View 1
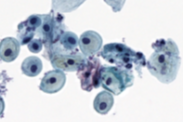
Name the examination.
Pap test, light microscopy.
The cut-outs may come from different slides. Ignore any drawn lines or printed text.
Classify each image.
Interpretation: parabasal cell(s).
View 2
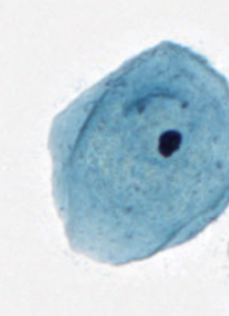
Superficial squamous cell(s).
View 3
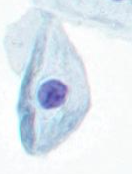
Intermediate squamous cell(s).
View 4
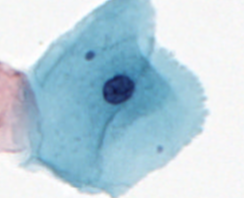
Intermediate squamous cell(s). Category: normal cellular component.
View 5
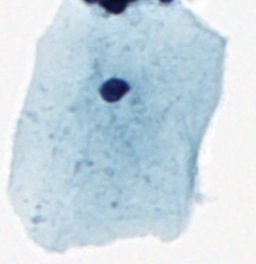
Seen here: superficial squamous cell(s) (category: normal cellular component).